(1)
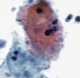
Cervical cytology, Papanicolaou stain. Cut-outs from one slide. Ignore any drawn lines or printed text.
Shift in flora suggestive of bacterial vaginosis.
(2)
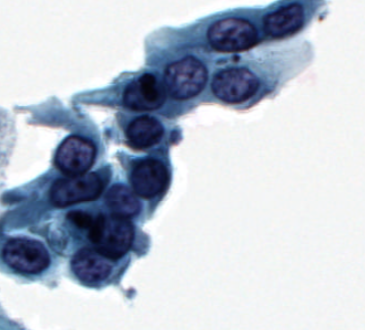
Endocervical glandular cell(s).
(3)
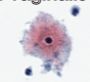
Shift in flora suggestive of bacterial vaginosis. Category: organism.
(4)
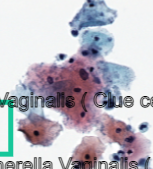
Shift in flora suggestive of bacterial vaginosis.
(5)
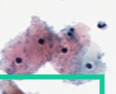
This shows shift in flora suggestive of bacterial vaginosis.